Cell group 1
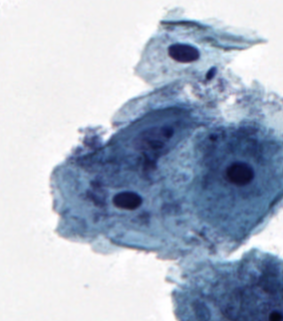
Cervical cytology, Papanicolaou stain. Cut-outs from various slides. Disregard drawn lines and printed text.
Interpretation: Gardnerella vaginalis.
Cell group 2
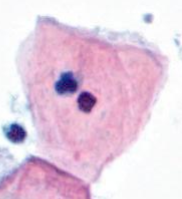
The finding here is superficial squamous cell(s).
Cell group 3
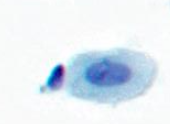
The finding here is intermediate squamous cell(s).